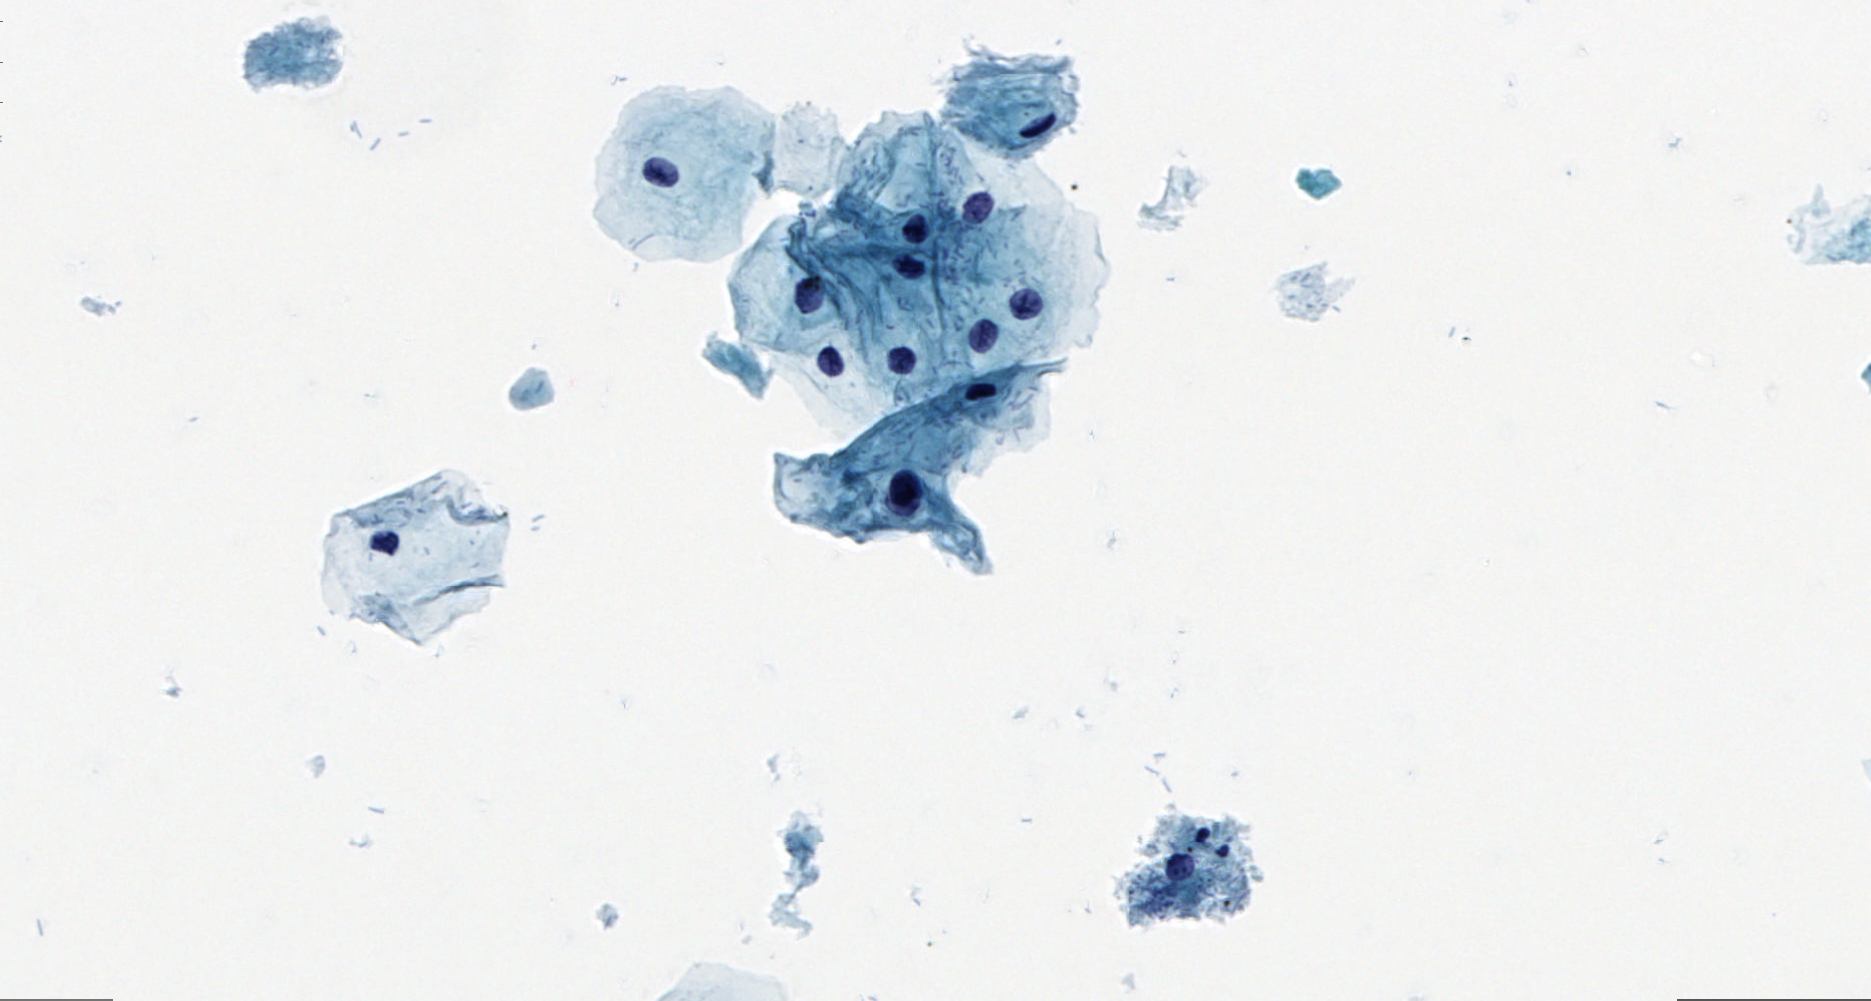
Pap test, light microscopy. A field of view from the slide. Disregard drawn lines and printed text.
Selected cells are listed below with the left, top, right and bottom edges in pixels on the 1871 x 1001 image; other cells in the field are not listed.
- left=281, top=443, right=544, bottom=685: intermediate squamous cell(s)
- left=561, top=59, right=789, bottom=294: intermediate squamous cell(s)